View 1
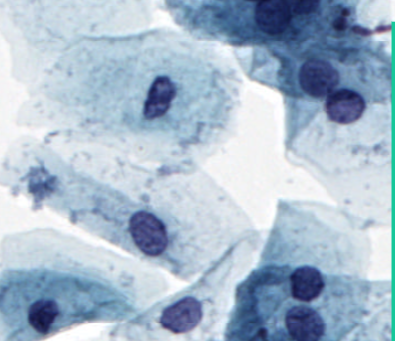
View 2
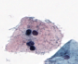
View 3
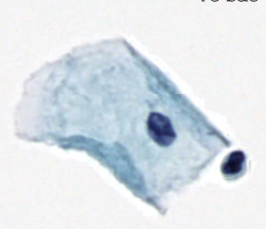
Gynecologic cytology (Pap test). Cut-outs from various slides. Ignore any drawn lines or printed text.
View 1: intermediate squamous cell(s)
View 2: superficial squamous cell(s)
View 3: intermediate squamous cell(s)